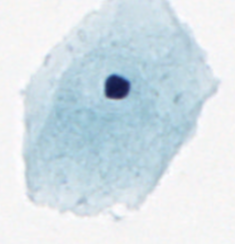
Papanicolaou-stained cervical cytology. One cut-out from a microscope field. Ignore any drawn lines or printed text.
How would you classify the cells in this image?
Seen here: superficial squamous cell(s) (category: normal cellular component).